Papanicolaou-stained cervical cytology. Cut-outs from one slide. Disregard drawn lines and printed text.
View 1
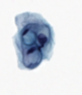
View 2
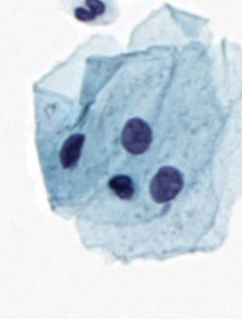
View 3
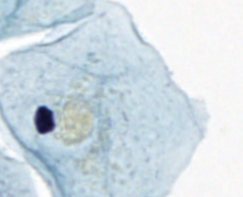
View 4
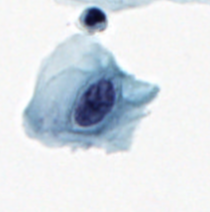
{"view_1": "ASC-US", "view_2": "intermediate squamous cell(s)", "view_3": "superficial squamous cell(s)", "view_4": "LSIL"}